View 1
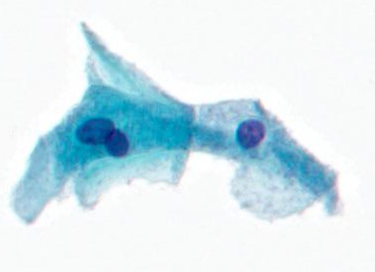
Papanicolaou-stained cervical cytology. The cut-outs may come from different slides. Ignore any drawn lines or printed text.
{"finding": "intermediate squamous cell(s)", "category": "normal cellular component"}
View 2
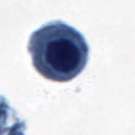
{"finding": "parabasal cell(s)", "category": "normal cellular component"}
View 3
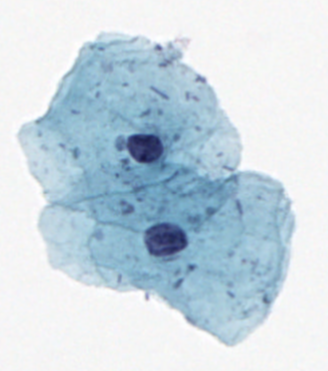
{"finding": "intermediate squamous cell(s)", "category": "normal cellular component"}
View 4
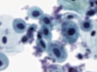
{"finding": "parabasal cell(s)", "category": "normal cellular component"}
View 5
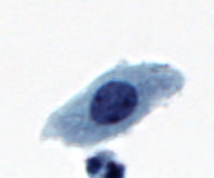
{"finding": "parabasal cell(s)", "category": "normal cellular component"}
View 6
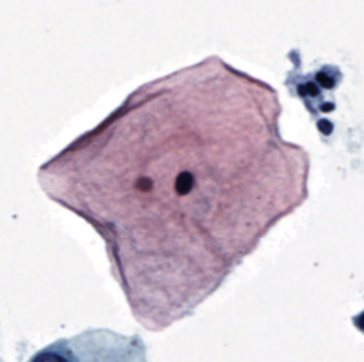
{"finding": "superficial squamous cell(s)", "category": "normal cellular component"}